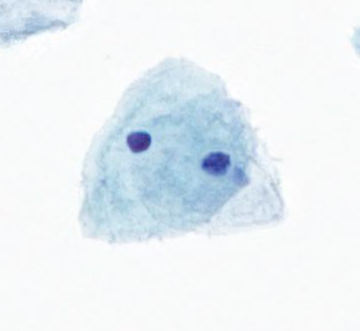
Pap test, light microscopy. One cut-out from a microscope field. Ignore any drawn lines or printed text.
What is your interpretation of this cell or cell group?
Seen here: superficial squamous cell(s) (category: normal cellular component).